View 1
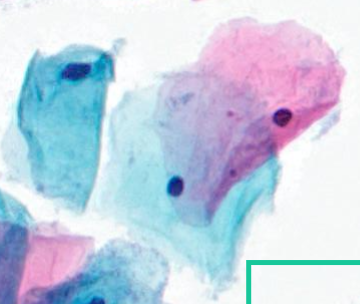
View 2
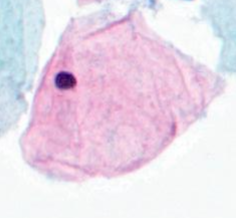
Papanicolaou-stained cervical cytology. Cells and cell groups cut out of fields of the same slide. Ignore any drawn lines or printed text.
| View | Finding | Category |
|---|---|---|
| 1 | superficial squamous cell(s) | normal cellular component |
| 2 | superficial squamous cell(s) | normal cellular component |